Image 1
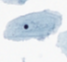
Cervical Pap test under the microscope.
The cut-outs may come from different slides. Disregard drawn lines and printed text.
Seen here: superficial squamous cell(s) (category: normal cellular component).
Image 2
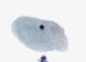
This shows superficial squamous cell(s).
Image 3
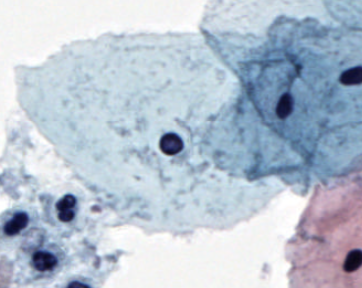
Read as Gardnerella vaginalis (shift in flora suggestive of bacterial vaginosis).
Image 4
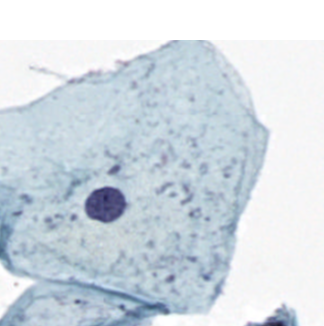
Intermediate squamous cell(s). Category: normal cellular component.
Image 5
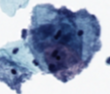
Gardnerella vaginalis (shift in flora suggestive of bacterial vaginosis).